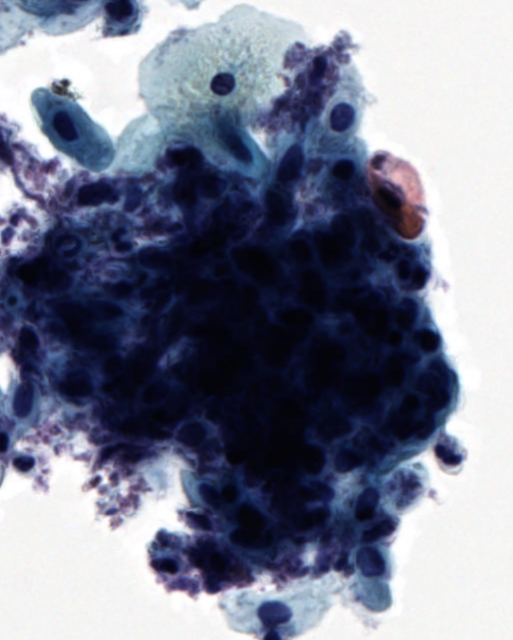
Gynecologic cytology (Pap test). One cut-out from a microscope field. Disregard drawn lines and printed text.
Finding: HSIL
Category: epithelial cell abnormality, squamous